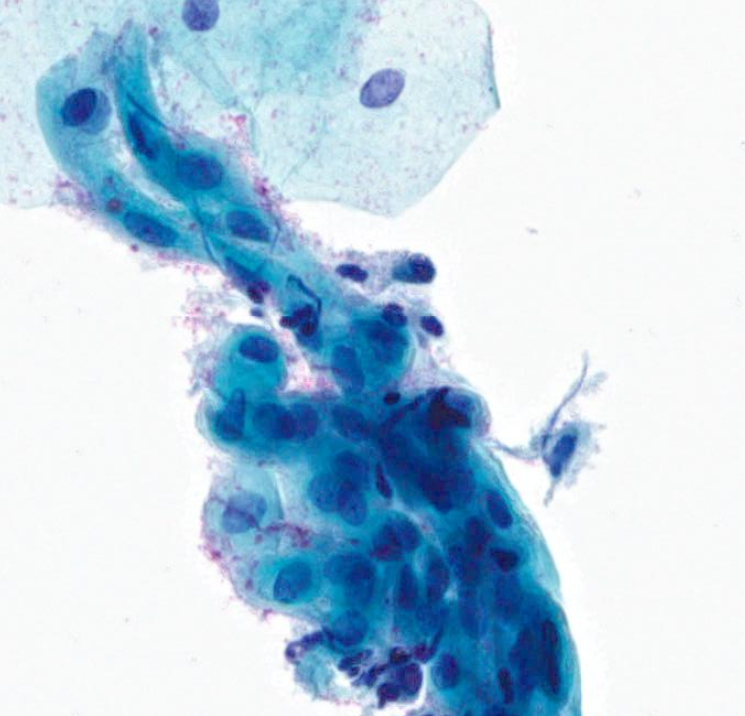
Gynecologic cytology (Pap test).
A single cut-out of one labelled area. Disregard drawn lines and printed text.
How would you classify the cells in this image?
Squamous metaplasia.